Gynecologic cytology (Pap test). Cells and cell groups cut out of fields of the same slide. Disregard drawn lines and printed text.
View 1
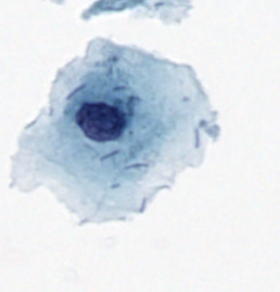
The finding here is intermediate squamous cell(s).
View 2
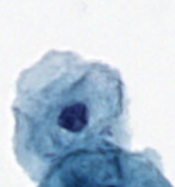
The finding here is intermediate squamous cell(s).
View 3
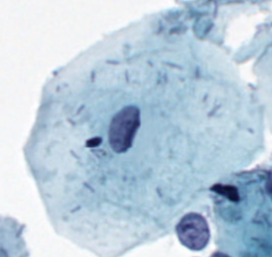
The finding here is intermediate squamous cell(s).